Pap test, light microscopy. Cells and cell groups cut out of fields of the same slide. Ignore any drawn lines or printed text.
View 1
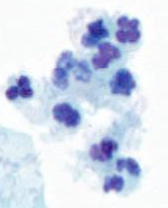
The finding here is neutrophil(s).
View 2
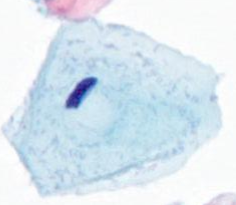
Seen here: intermediate squamous cell(s) (category: normal cellular component).